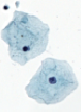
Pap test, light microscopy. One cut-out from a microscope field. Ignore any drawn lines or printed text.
{"finding": "intermediate squamous cell(s)", "category": "normal cellular component"}